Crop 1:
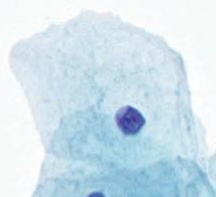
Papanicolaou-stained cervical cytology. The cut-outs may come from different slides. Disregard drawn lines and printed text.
Finding: intermediate squamous cell(s)
Category: normal cellular component
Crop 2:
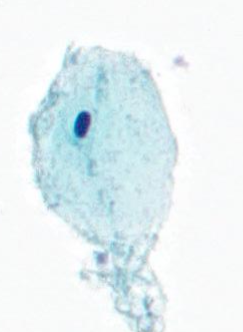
Finding: superficial squamous cell(s)
Category: normal cellular component
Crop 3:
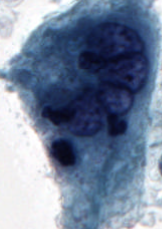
Finding: LSIL
Category: epithelial cell abnormality, squamous
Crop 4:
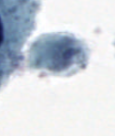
Finding: Trichomonas vaginalis
Category: organism
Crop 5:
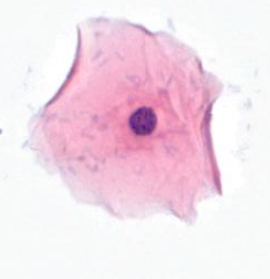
Finding: superficial squamous cell(s)
Category: normal cellular component